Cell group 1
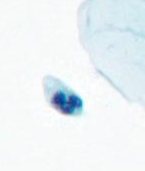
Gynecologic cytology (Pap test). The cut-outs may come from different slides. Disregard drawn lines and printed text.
Interpretation: neutrophil(s).
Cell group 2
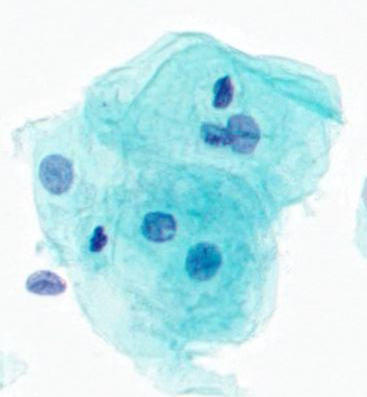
Read as intermediate squamous cell(s).
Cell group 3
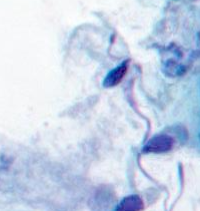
Endocervical glandular cell(s).